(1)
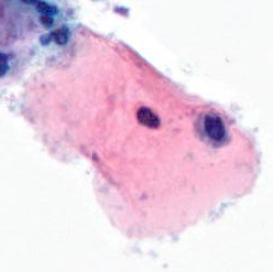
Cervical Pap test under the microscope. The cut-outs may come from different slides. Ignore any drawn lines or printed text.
{"finding": "superficial squamous cell(s)", "category": "normal cellular component"}
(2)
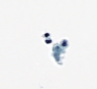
{"finding": "neutrophil(s)"}
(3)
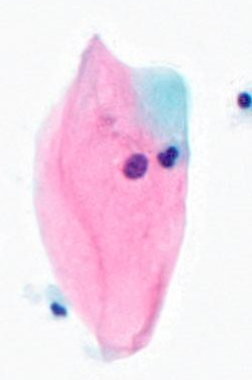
{"finding": "superficial squamous cell(s)", "category": "normal cellular component"}
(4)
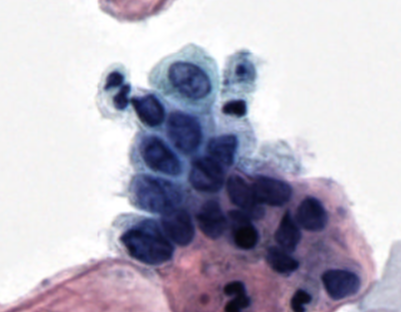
{"finding": "basal cell(s)", "category": "normal cellular component"}
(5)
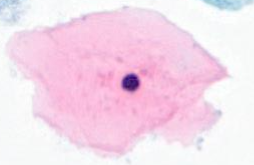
{"finding": "superficial squamous cell(s)", "category": "normal cellular component"}